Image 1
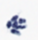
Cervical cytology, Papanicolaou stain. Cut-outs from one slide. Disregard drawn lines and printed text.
Finding: polymorphonuclear neutrophil(s)
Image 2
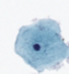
Finding: superficial squamous cell(s)
Category: normal cellular component
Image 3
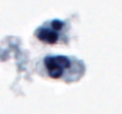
Finding: polymorphonuclear neutrophil(s)
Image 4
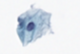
Finding: intermediate squamous cell(s)
Category: normal cellular component